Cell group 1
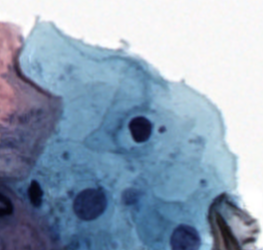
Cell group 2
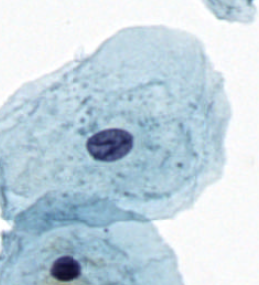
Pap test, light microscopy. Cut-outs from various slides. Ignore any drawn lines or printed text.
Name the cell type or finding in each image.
Cell group 1: superficial squamous cell(s)
Cell group 2: intermediate squamous cell(s)